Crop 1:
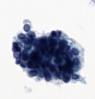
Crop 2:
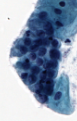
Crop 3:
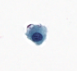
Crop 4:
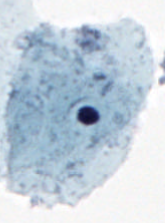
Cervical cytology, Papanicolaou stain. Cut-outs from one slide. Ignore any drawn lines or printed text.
Crop 1: endometrial cells
Crop 2: HSIL
Crop 3: atypical squamous cells, cannot exclude HSIL (ASC-H)
Crop 4: intermediate squamous cell(s)